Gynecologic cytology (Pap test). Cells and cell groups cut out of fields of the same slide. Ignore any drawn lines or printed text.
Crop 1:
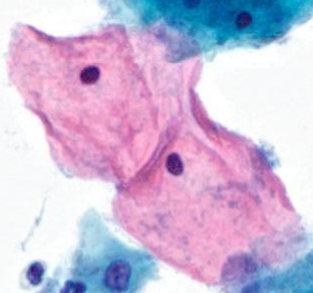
Superficial squamous cell(s). Category: normal cellular component.
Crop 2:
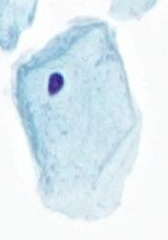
The finding here is intermediate squamous cell(s).
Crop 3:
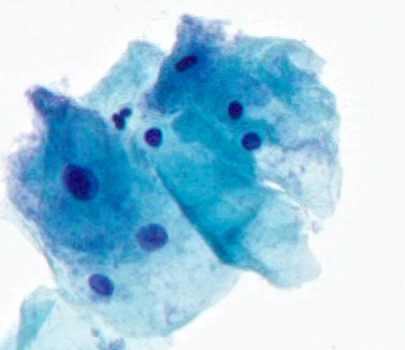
Intermediate squamous cell(s). Category: normal cellular component.
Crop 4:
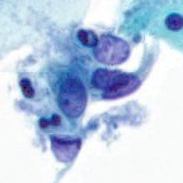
Interpretation: atypical endocervical cells, NOS.
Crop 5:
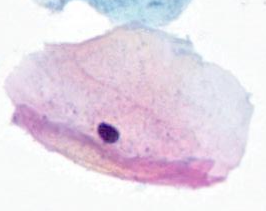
Read as superficial squamous cell(s).
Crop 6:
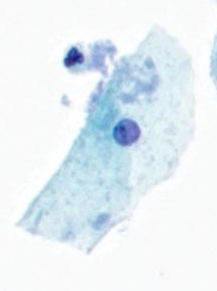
Intermediate squamous cell(s).
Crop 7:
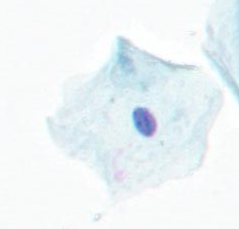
Intermediate squamous cell(s). Category: normal cellular component.
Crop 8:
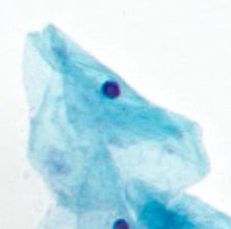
Superficial squamous cell(s).